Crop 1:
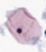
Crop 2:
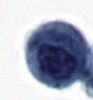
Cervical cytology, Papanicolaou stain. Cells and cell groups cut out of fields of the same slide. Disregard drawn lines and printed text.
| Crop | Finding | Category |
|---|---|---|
| 1 | superficial squamous cell(s) | normal cellular component |
| 2 | parabasal cell(s) | normal cellular component |